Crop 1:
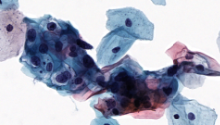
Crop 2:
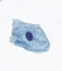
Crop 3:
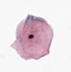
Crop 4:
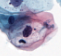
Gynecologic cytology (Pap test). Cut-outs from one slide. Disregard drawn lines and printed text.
Crop 1: low-grade squamous intraepithelial lesion (LSIL)
Crop 2: intermediate squamous cell(s)
Crop 3: superficial squamous cell(s)
Crop 4: low-grade squamous intraepithelial lesion (LSIL)